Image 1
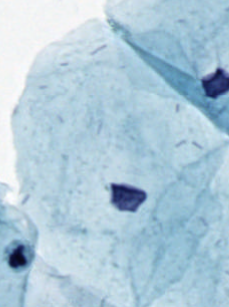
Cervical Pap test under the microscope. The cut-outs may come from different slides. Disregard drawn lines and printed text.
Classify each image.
Intermediate squamous cell(s). Category: normal cellular component.
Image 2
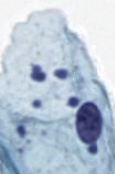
Intermediate squamous cell(s).
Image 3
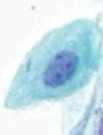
Squamous metaplasia.
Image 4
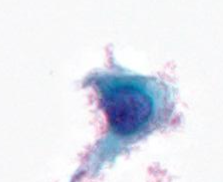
HSIL. Category: epithelial cell abnormality, squamous.
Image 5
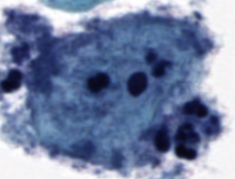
Seen here: shift in flora suggestive of bacterial vaginosis (category: organism).